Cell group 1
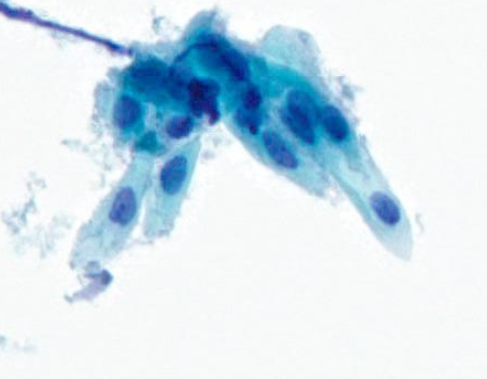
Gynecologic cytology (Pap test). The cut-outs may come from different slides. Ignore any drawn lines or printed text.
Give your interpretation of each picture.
Interpretation: parabasal cell(s).
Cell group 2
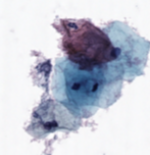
Intermediate squamous cell(s).
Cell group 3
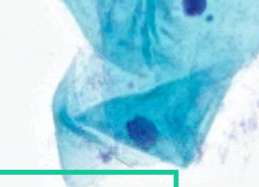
This shows intermediate squamous cell(s).